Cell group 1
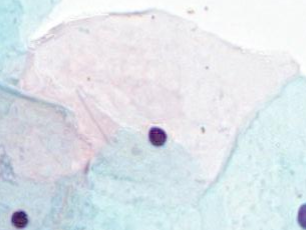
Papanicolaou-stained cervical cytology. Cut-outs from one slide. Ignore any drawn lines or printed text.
The finding here is superficial squamous cell(s).
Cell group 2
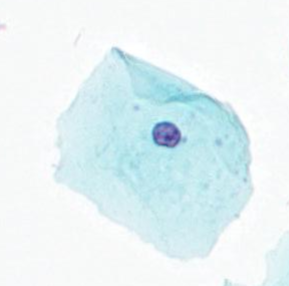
This shows intermediate squamous cell(s).
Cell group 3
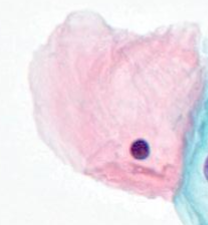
Superficial squamous cell(s).
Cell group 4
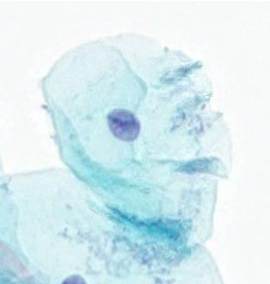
Intermediate squamous cell(s). Category: normal cellular component.